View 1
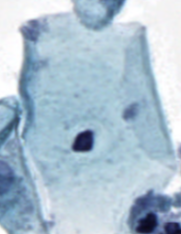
Papanicolaou-stained cervical cytology.
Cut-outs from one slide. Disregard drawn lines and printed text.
Interpretation: superficial squamous cell(s).
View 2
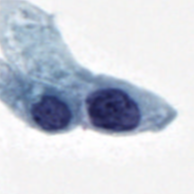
Endocervical glandular cell(s).
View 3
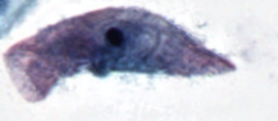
The finding here is superficial squamous cell(s).